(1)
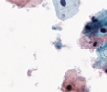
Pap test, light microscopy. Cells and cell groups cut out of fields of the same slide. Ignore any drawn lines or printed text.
Read as Trichomonas vaginalis.
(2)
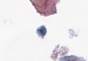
Read as Trichomonas vaginalis.
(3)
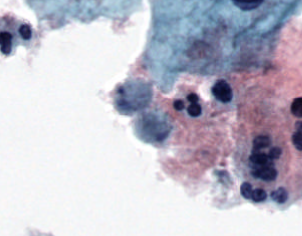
Trichomonas vaginalis. Category: organism.
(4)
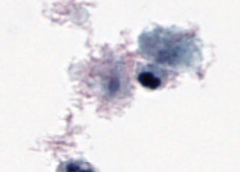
Trichomonas vaginalis.
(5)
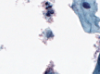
The finding here is Trichomonas vaginalis.
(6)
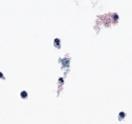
This shows Trichomonas vaginalis.